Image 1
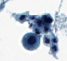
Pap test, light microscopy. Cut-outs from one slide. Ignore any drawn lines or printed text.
The finding here is parabasal cell(s).
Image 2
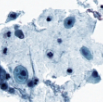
This shows parabasal cell(s).